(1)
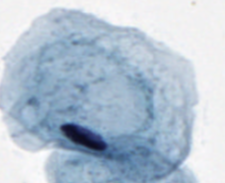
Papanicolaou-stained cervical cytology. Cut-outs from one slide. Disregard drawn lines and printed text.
{"finding": "superficial squamous cell(s)", "category": "normal cellular component"}
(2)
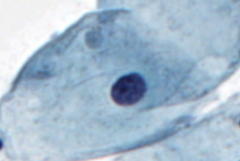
{"finding": "intermediate squamous cell(s)", "category": "normal cellular component"}
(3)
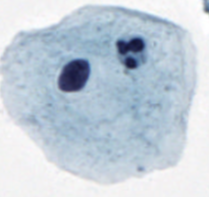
{"finding": "intermediate squamous cell(s)", "category": "normal cellular component"}